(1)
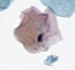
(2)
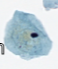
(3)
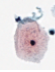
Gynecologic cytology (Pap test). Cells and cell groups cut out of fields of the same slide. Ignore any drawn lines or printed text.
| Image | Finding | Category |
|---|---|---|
| 1 | superficial squamous cell(s) | normal cellular component |
| 2 | intermediate squamous cell(s) | normal cellular component |
| 3 | superficial squamous cell(s) | normal cellular component |